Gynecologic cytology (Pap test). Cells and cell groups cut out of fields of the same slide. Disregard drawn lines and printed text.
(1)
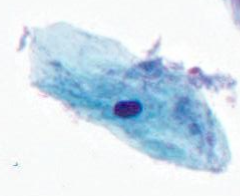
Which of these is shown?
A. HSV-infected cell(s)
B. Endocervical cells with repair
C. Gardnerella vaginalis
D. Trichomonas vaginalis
C. Gardnerella vaginalis
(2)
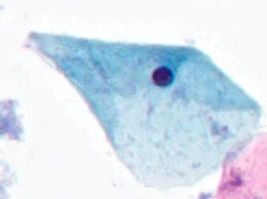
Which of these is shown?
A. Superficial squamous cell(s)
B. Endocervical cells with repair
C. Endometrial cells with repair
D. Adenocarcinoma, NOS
A. Superficial squamous cell(s)